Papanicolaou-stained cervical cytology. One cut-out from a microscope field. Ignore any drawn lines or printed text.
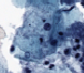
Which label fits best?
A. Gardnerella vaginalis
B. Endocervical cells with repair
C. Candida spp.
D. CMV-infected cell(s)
A. Gardnerella vaginalis